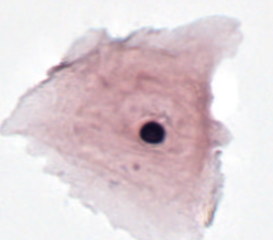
Cervical Pap test under the microscope.
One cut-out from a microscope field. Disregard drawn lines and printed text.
{"finding": "superficial squamous cell(s)", "category": "normal cellular component"}